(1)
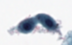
Papanicolaou-stained cervical cytology.
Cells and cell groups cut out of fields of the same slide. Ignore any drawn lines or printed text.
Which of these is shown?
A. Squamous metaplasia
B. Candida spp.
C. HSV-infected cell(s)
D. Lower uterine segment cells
A. Squamous metaplasia
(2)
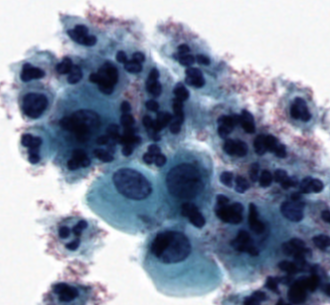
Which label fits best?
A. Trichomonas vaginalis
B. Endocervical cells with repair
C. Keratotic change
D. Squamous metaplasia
D. Squamous metaplasia